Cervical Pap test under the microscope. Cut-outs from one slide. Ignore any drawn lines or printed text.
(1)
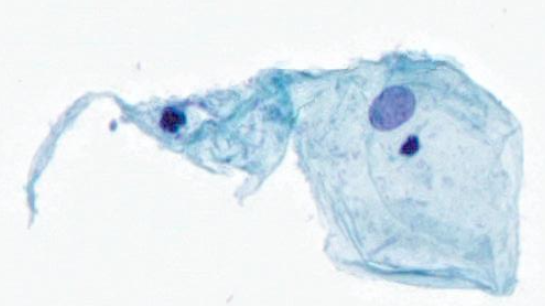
The finding here is intermediate squamous cell(s).
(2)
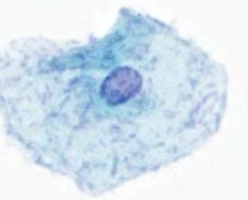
Intermediate squamous cell(s). Category: normal cellular component.